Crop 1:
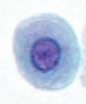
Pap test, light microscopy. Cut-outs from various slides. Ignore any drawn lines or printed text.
{"finding": "ASC-H", "category": "epithelial cell abnormality, squamous"}
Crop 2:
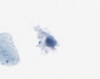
{"finding": "Trichomonas vaginalis", "category": "organism"}
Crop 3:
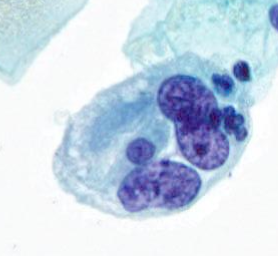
{"finding": "HSIL", "category": "epithelial cell abnormality, squamous"}